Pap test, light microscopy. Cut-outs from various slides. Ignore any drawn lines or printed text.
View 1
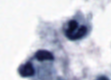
Polymorphonuclear neutrophil(s).
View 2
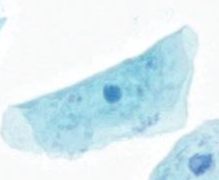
Interpretation: intermediate squamous cell(s).
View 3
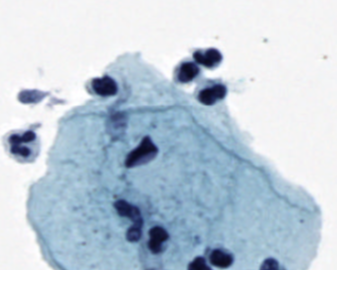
The finding here is superficial squamous cell(s).
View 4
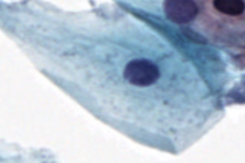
Seen here: intermediate squamous cell(s) (category: normal cellular component).
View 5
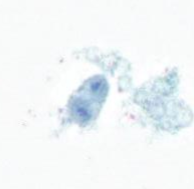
Read as Trichomonas vaginalis.
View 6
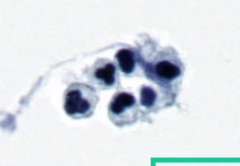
Read as polymorphonuclear neutrophil(s).
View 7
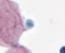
Trichomonas vaginalis.
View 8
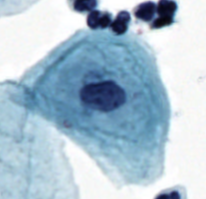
This shows intermediate squamous cell(s).